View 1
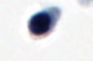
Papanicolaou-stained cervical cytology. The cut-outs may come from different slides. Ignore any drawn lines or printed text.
Interpretation: lymphocyte(s).
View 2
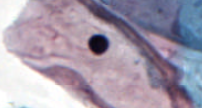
Seen here: superficial squamous cell(s) (category: normal cellular component).